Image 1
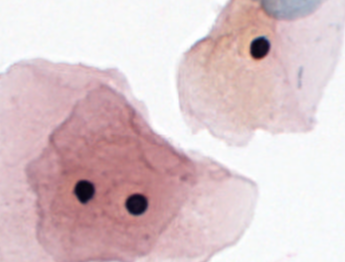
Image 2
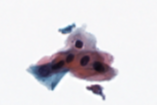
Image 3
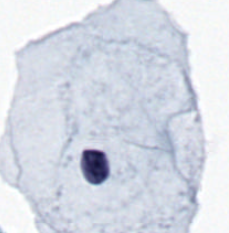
Papanicolaou-stained cervical cytology.
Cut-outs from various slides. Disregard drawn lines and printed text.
Image 1: superficial squamous cell(s)
Image 2: keratotic change
Image 3: intermediate squamous cell(s)